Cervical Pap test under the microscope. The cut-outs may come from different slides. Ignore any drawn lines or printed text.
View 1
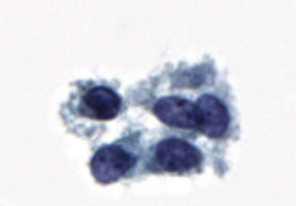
Endocervical glandular cell(s).
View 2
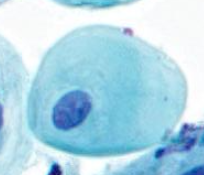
Intermediate squamous cell(s). Category: normal cellular component.
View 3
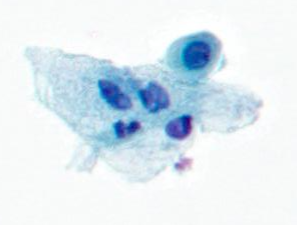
Squamous metaplasia. Category: non-neoplastic finding.
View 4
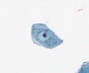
Interpretation: squamous cell(s) with a perinuclear halo.
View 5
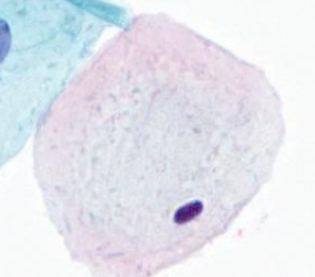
The finding here is superficial squamous cell(s).
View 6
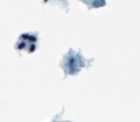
Seen here: Trichomonas vaginalis (category: organism).
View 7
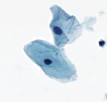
The finding here is intermediate squamous cell(s).
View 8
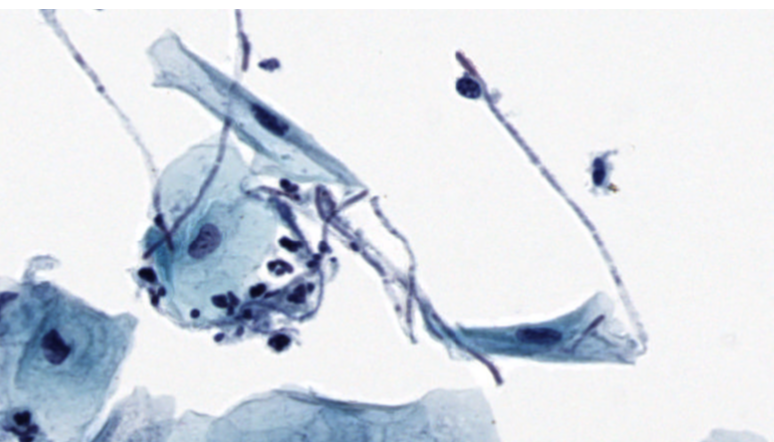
Read as Candida spp.